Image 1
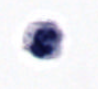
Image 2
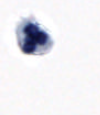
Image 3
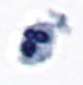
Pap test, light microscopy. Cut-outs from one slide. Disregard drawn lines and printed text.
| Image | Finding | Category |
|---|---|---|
| 1 | polymorphonuclear neutrophil(s) | - |
| 2 | polymorphonuclear neutrophil(s) | - |
| 3 | polymorphonuclear neutrophil(s) | - |